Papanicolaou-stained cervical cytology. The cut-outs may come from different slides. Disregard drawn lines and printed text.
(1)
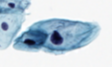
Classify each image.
This shows atypical squamous cells of undetermined significance (ASC-US).
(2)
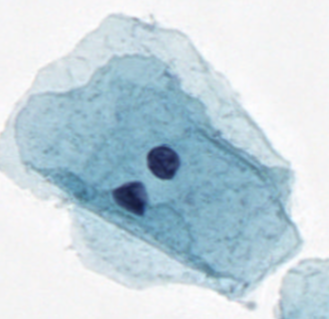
Seen here: intermediate squamous cell(s) (category: normal cellular component).
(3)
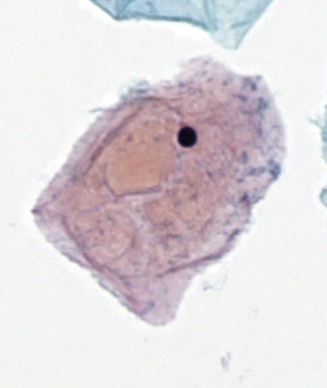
This shows superficial squamous cell(s).
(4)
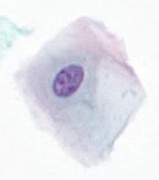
Keratotic change.